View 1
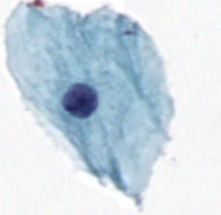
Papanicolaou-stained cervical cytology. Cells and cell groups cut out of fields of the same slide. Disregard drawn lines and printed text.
{"finding": "intermediate squamous cell(s)", "category": "normal cellular component"}
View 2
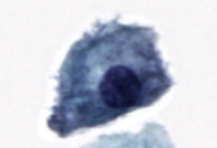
{"finding": "ASC-US", "category": "epithelial cell abnormality, squamous"}
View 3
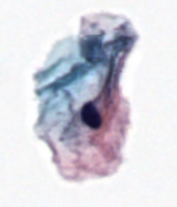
{"finding": "superficial squamous cell(s)", "category": "normal cellular component"}
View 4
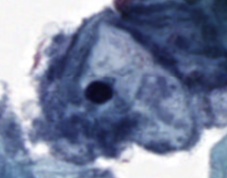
{"finding": "Gardnerella vaginalis", "category": "organism"}
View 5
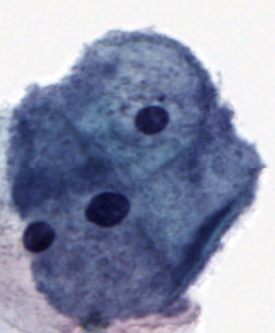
{"finding": "Gardnerella vaginalis", "category": "organism"}
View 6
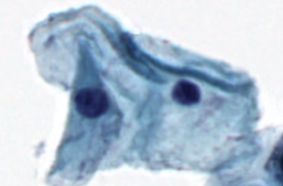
{"finding": "intermediate squamous cell(s)", "category": "normal cellular component"}
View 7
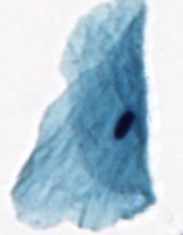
{"finding": "superficial squamous cell(s)", "category": "normal cellular component"}
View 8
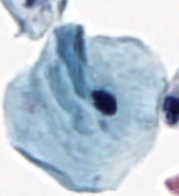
{"finding": "superficial squamous cell(s)", "category": "normal cellular component"}